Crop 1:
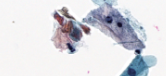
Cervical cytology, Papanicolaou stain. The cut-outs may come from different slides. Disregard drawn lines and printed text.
Seen here: keratotic change (category: non-neoplastic finding).
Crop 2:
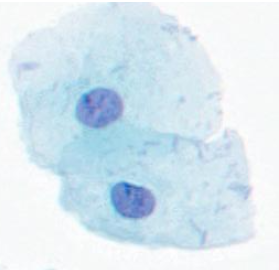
This shows intermediate squamous cell(s).
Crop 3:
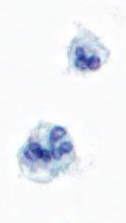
The finding here is neutrophil(s).
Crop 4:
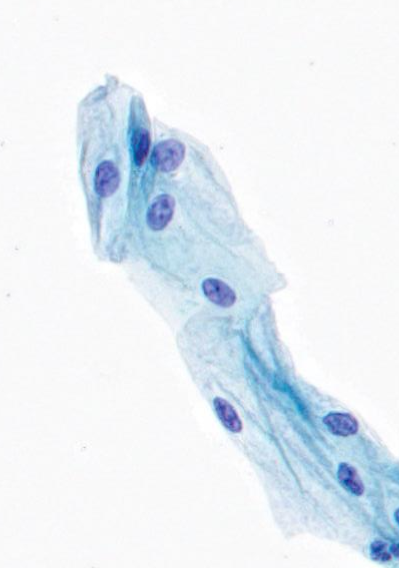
Interpretation: intermediate squamous cell(s).
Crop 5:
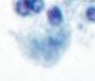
Read as Trichomonas vaginalis.
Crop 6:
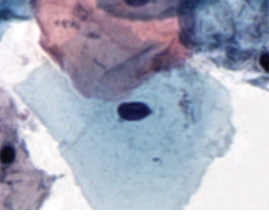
Interpretation: intermediate squamous cell(s).
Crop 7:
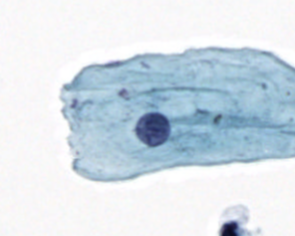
Interpretation: intermediate squamous cell(s).
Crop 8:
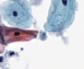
Seen here: Trichomonas vaginalis (category: organism).